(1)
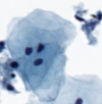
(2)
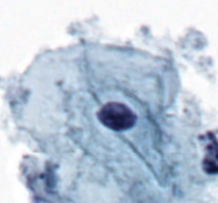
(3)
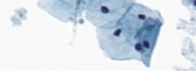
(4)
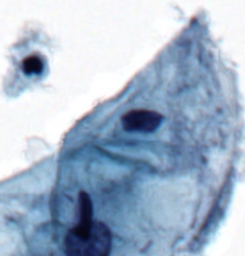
Pap test, light microscopy.
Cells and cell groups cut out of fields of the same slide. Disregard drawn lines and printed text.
Image 1: intermediate squamous cell(s)
Image 2: intermediate squamous cell(s)
Image 3: superficial squamous cell(s)
Image 4: intermediate squamous cell(s)